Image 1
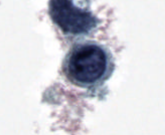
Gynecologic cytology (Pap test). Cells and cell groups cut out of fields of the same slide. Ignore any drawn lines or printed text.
The finding here is atypical glandular cells, NOS.
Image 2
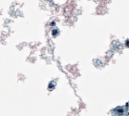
Seen here: Candida spp. (category: organism).
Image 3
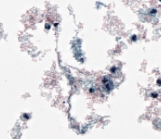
Seen here: Candida spp. (category: organism).
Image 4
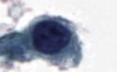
The finding here is atypical glandular cells, NOS.
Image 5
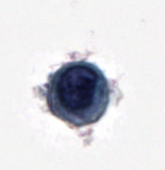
The finding here is atypical glandular cells, NOS.
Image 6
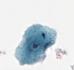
Intermediate squamous cell(s). Category: normal cellular component.
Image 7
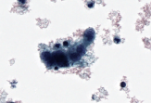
Read as atypical glandular cells, NOS.
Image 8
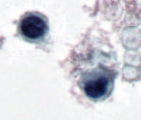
Atypical glandular cells, NOS.